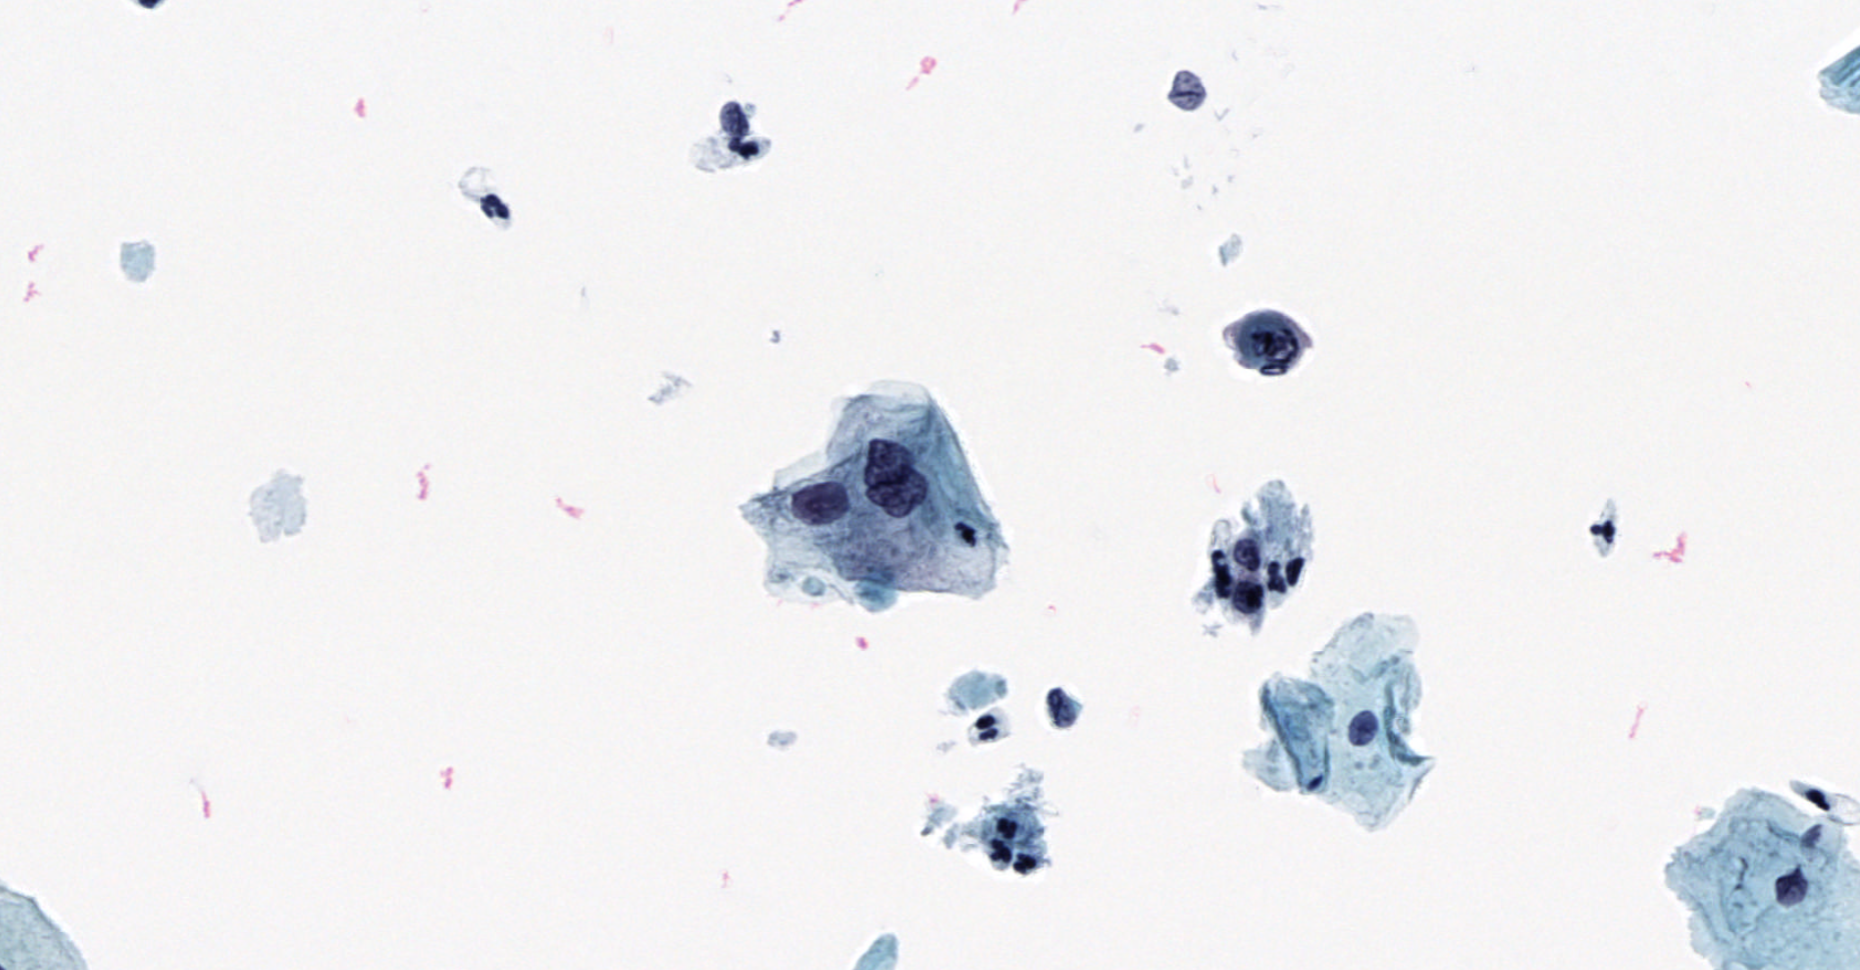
Cervical cytology, Papanicolaou stain.
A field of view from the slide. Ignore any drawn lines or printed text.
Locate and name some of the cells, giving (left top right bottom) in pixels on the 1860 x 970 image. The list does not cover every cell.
LSIL at (731 385 1080 659)
Intermediate squamous cell(s) at (1197 583 1466 822)
Intermediate squamous cell(s) at (1595 757 1860 970)